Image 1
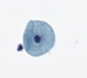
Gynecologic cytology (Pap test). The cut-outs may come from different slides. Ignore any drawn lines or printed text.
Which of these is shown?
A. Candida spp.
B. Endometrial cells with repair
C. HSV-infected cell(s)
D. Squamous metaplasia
D. Squamous metaplasia
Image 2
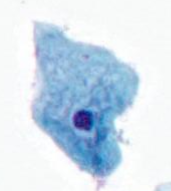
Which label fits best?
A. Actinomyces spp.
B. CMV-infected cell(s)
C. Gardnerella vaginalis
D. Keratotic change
C. Gardnerella vaginalis